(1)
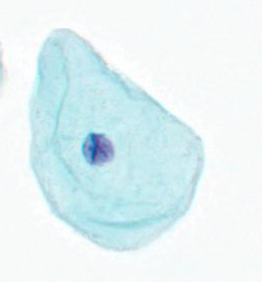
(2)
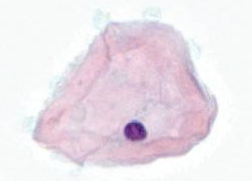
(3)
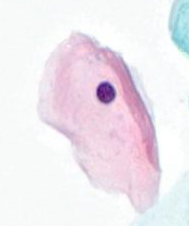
Papanicolaou-stained cervical cytology.
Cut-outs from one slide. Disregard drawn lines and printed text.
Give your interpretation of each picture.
Image 1: intermediate squamous cell(s)
Image 2: superficial squamous cell(s)
Image 3: superficial squamous cell(s)